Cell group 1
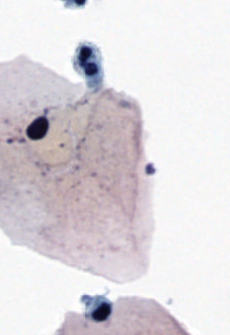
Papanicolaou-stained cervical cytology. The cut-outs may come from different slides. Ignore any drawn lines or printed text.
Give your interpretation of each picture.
Interpretation: superficial squamous cell(s).
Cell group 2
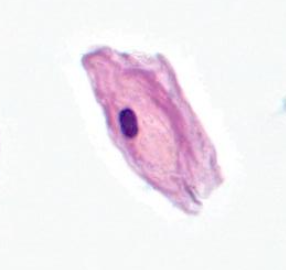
Seen here: superficial squamous cell(s) (category: normal cellular component).
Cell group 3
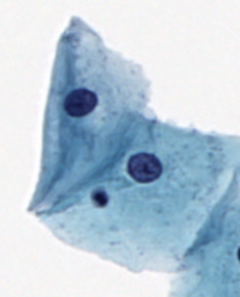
Intermediate squamous cell(s). Category: normal cellular component.
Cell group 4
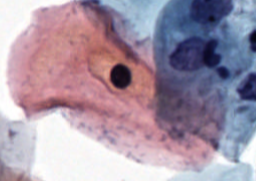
Superficial squamous cell(s).
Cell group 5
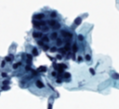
Seen here: endocervical cell(s) (category: normal cellular component).
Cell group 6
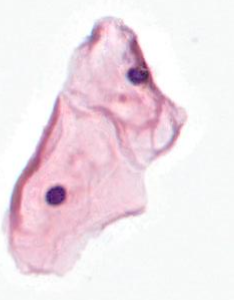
Superficial squamous cell(s). Category: normal cellular component.
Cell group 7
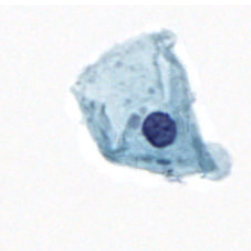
Interpretation: intermediate squamous cell(s).
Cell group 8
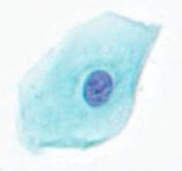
Interpretation: intermediate squamous cell(s).